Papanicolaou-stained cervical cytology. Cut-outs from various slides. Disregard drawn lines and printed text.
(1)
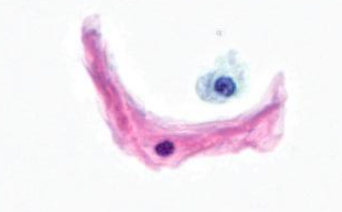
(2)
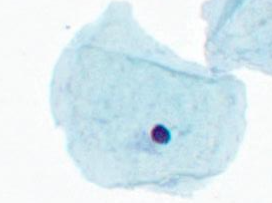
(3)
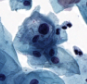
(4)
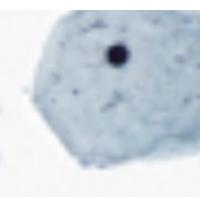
Image 1: superficial squamous cell(s)
Image 2: superficial squamous cell(s)
Image 3: LSIL
Image 4: superficial squamous cell(s)